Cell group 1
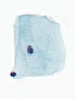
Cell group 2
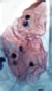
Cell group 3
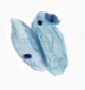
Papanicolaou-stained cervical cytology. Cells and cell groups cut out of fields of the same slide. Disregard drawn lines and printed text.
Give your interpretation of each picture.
Cell group 1: superficial squamous cell(s)
Cell group 2: superficial squamous cell(s)
Cell group 3: intermediate squamous cell(s)